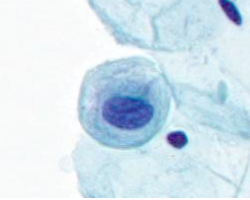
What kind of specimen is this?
Cervical cytology, Papanicolaou stain.
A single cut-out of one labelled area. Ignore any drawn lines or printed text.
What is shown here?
Interpretation: ASC-US.